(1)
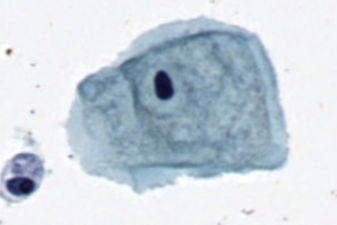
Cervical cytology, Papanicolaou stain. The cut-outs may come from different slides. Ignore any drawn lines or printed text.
Finding: superficial squamous cell(s)
Category: normal cellular component
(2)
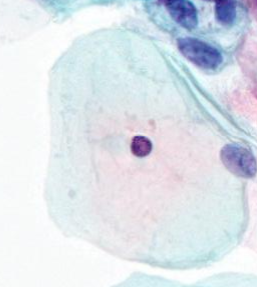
Finding: atypical squamous cells, cannot exclude HSIL (ASC-H)
Category: epithelial cell abnormality, squamous
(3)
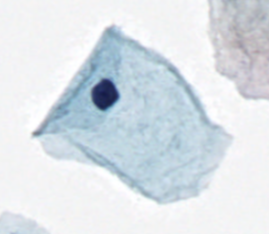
Finding: superficial squamous cell(s)
Category: normal cellular component